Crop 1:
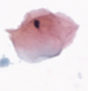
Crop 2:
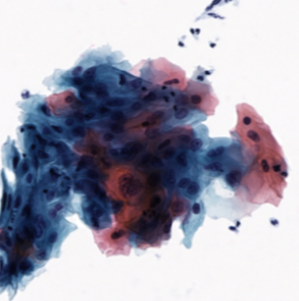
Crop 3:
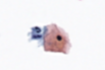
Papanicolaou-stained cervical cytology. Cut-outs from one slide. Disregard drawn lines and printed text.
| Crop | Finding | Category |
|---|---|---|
| 1 | superficial squamous cell(s) | normal cellular component |
| 2 | low-grade squamous intraepithelial lesion (LSIL) | epithelial cell abnormality, squamous |
| 3 | superficial squamous cell(s) | normal cellular component |